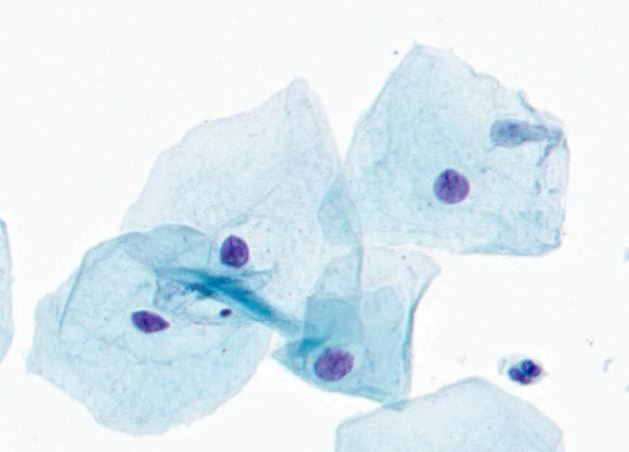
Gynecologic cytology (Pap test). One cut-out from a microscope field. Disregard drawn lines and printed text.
{"finding": "intermediate squamous cell(s)", "category": "normal cellular component"}